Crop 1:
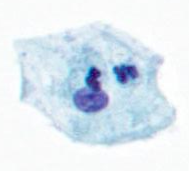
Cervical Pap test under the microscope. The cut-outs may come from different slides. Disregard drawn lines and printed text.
Intermediate squamous cell(s).
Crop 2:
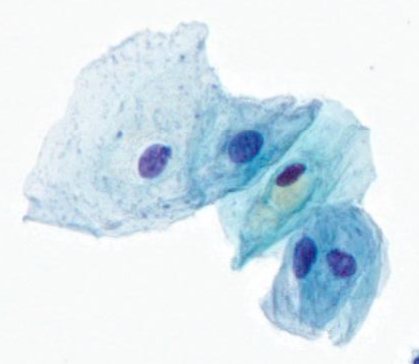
Seen here: intermediate squamous cell(s) (category: normal cellular component).
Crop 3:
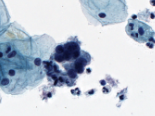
Atypical glandular cells, not otherwise specified (AGC-NOS).
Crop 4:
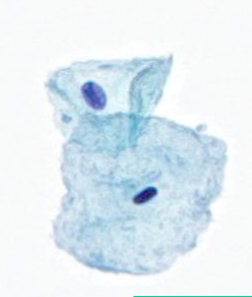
Superficial squamous cell(s). Category: normal cellular component.
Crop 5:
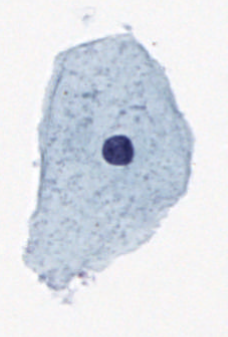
The finding here is intermediate squamous cell(s).
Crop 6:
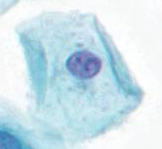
Intermediate squamous cell(s).
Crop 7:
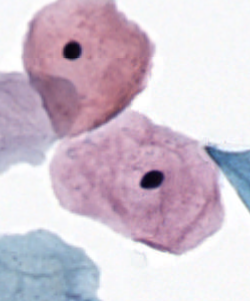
Superficial squamous cell(s). Category: normal cellular component.
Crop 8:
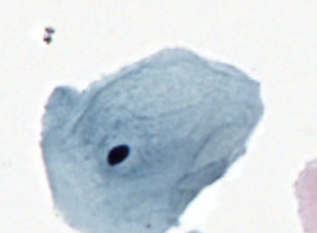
Interpretation: superficial squamous cell(s).